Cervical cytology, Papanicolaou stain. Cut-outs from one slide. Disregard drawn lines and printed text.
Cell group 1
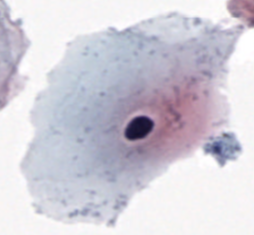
Finding: superficial squamous cell(s)
Category: normal cellular component
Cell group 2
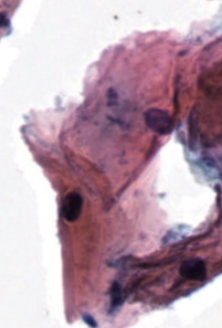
Finding: superficial squamous cell(s)
Category: normal cellular component
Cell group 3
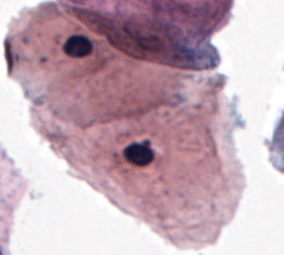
Finding: superficial squamous cell(s)
Category: normal cellular component